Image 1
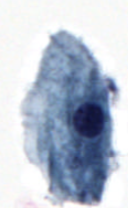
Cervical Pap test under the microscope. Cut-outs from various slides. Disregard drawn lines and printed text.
Interpretation: intermediate squamous cell(s).
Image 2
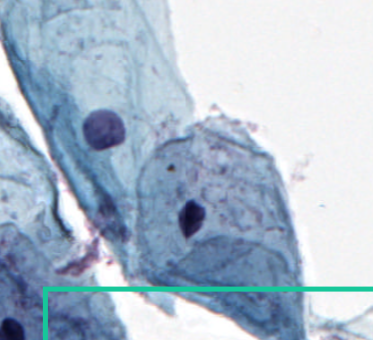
Read as intermediate squamous cell(s).
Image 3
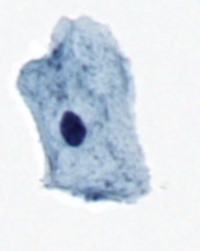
Intermediate squamous cell(s). Category: normal cellular component.
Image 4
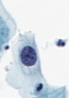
Low-grade squamous intraepithelial lesion (LSIL).
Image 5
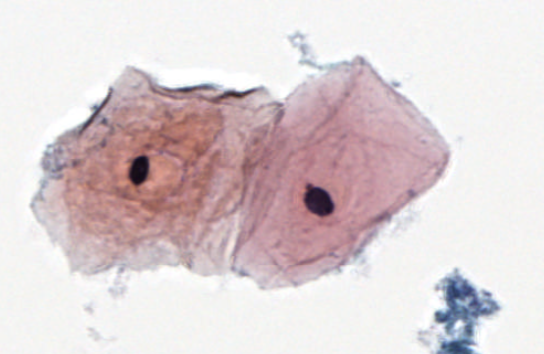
Seen here: superficial squamous cell(s) (category: normal cellular component).
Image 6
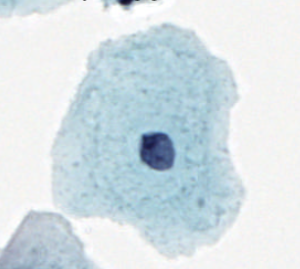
Intermediate squamous cell(s).
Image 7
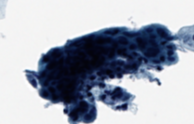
This shows parabasal cell(s).
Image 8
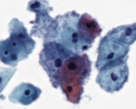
Shift in flora suggestive of bacterial vaginosis.